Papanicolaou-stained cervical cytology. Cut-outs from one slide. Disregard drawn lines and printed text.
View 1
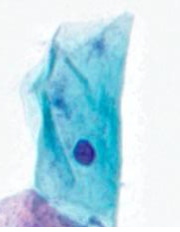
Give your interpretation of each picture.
Superficial squamous cell(s).
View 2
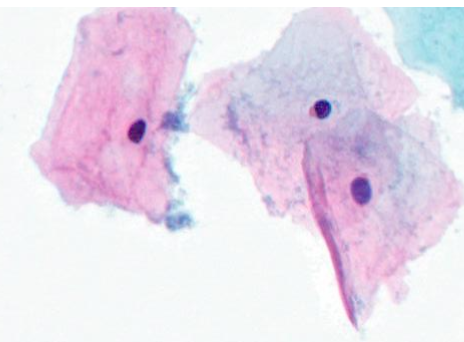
Seen here: superficial squamous cell(s) (category: normal cellular component).
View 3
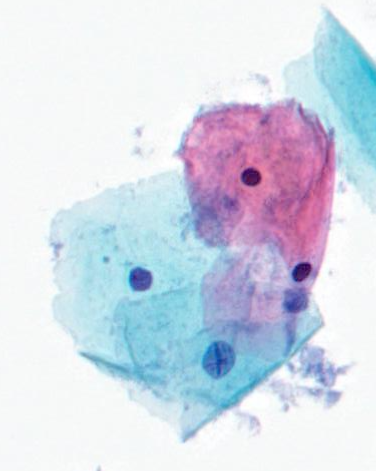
Intermediate squamous cell(s).
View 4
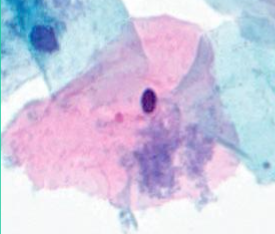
Superficial squamous cell(s).
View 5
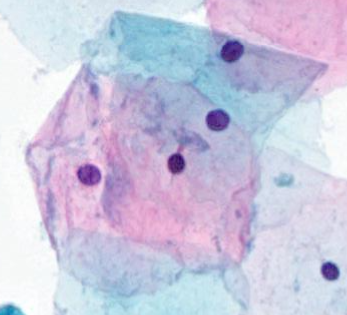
Read as superficial squamous cell(s).
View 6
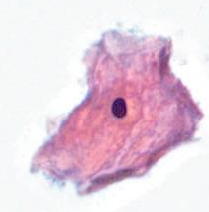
This shows superficial squamous cell(s).
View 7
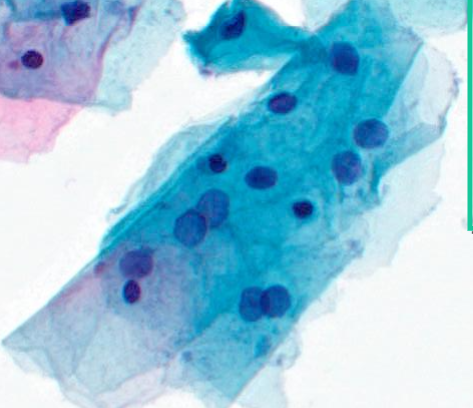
Interpretation: intermediate squamous cell(s).
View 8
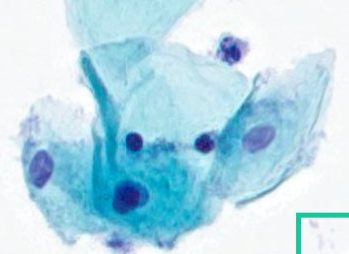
The finding here is intermediate squamous cell(s).